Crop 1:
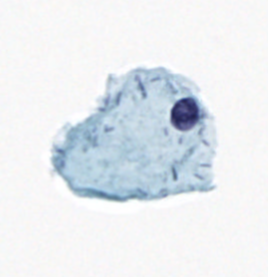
Papanicolaou-stained cervical cytology.
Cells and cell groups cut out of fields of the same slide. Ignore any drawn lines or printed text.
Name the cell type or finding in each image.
Intermediate squamous cell(s).
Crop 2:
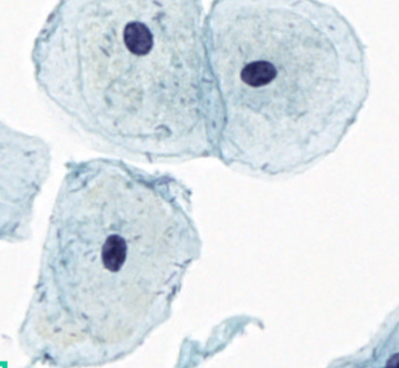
The finding here is intermediate squamous cell(s).
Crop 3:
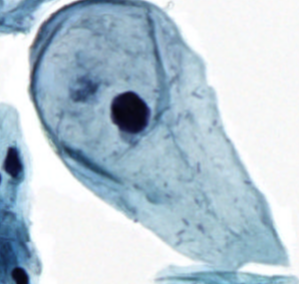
The finding here is ASC-US.
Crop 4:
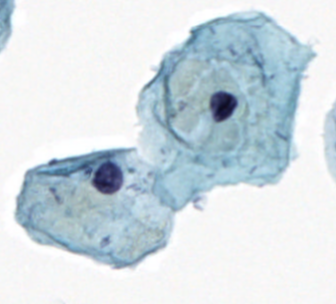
Seen here: intermediate squamous cell(s) (category: normal cellular component).
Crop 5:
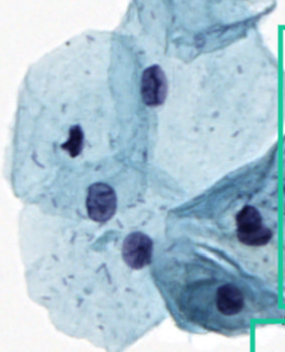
This shows intermediate squamous cell(s).
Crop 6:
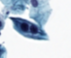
This shows LSIL.
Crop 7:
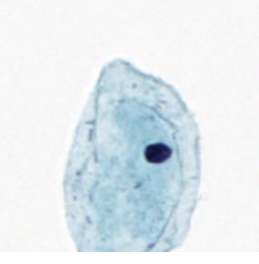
Interpretation: superficial squamous cell(s).
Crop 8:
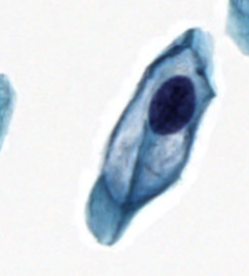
Seen here: LSIL (category: epithelial cell abnormality, squamous).